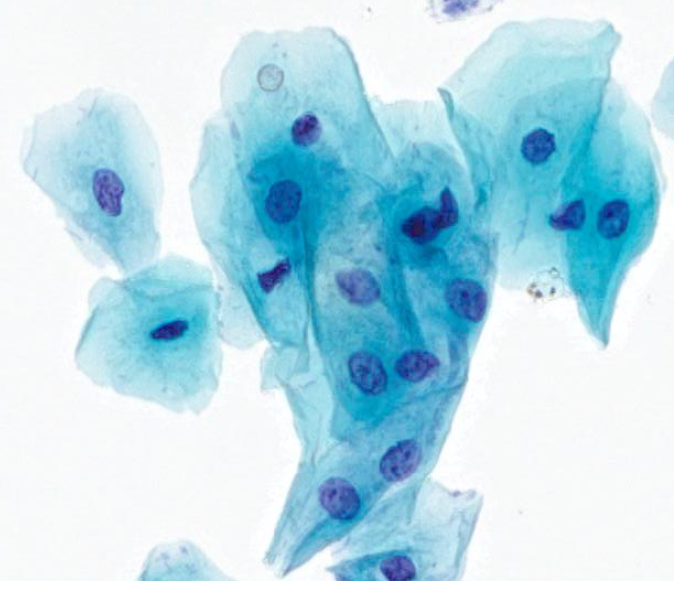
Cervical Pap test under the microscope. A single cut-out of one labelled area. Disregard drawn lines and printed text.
This shows intermediate squamous cell(s).